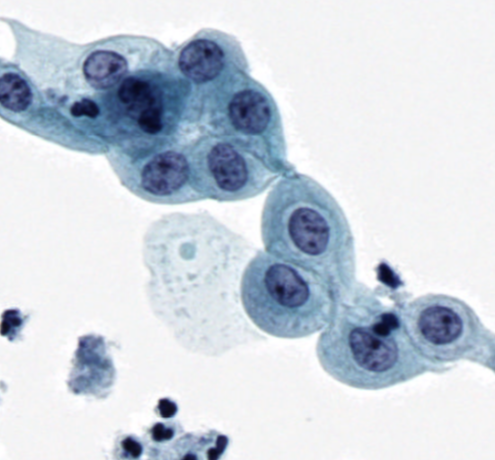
Pap test, light microscopy.
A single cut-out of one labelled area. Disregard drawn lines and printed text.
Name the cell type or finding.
Squamous metaplasia.